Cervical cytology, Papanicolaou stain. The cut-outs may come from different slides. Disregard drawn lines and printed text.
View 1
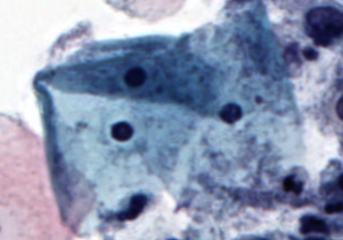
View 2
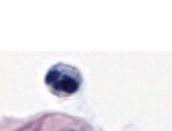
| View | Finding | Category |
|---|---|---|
| 1 | intermediate squamous cell(s) | normal cellular component |
| 2 | polymorphonuclear neutrophil(s) | - |